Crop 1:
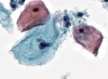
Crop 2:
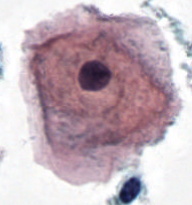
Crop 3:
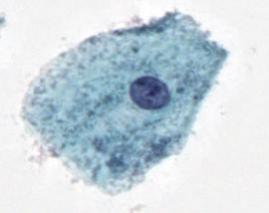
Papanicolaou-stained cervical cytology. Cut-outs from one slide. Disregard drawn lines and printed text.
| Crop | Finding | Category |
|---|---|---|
| 1 | superficial squamous cell(s) | normal cellular component |
| 2 | intermediate squamous cell(s) | normal cellular component |
| 3 | intermediate squamous cell(s) | normal cellular component |